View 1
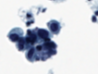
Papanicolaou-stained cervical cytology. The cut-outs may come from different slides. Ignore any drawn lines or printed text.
The finding here is atypical squamous cells, cannot exclude HSIL (ASC-H).
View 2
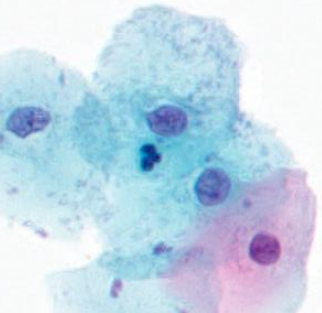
This shows Gardnerella vaginalis (shift in flora suggestive of bacterial vaginosis).
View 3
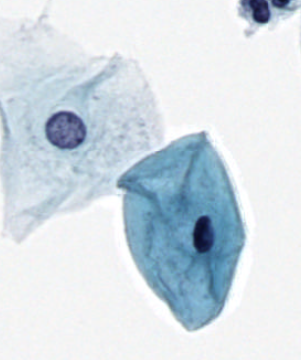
The finding here is intermediate squamous cell(s).
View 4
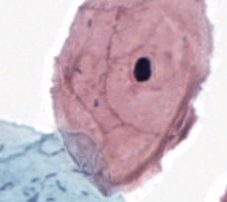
Superficial squamous cell(s).
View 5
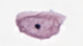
Seen here: superficial squamous cell(s) (category: normal cellular component).
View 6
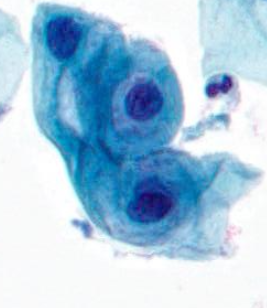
The finding here is low-grade squamous intraepithelial lesion (LSIL).